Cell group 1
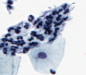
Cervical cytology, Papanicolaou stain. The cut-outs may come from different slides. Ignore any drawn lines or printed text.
Finding: polymorphonuclear neutrophil(s)
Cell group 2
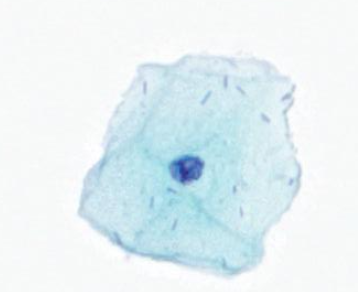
Finding: intermediate squamous cell(s)
Category: normal cellular component
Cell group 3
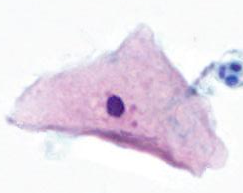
Finding: superficial squamous cell(s)
Category: normal cellular component
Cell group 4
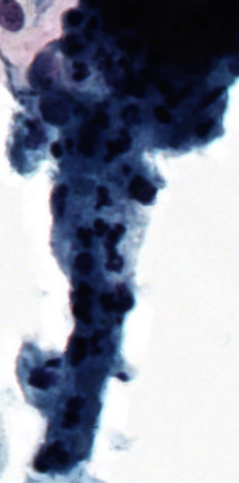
Finding: polymorphonuclear neutrophil(s)
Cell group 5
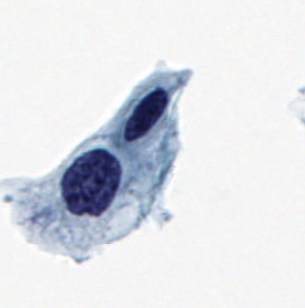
Finding: low-grade squamous intraepithelial lesion (LSIL)
Category: epithelial cell abnormality, squamous
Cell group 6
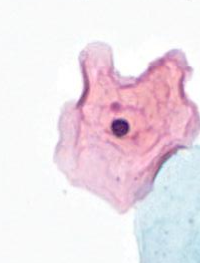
Finding: superficial squamous cell(s)
Category: normal cellular component